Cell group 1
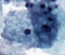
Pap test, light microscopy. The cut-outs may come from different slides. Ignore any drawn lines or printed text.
Finding: Gardnerella vaginalis (shift in flora suggestive of bacterial vaginosis)
Category: organism
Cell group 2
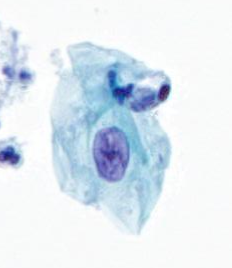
Finding: squamous cell(s) with repair
Category: non-neoplastic finding
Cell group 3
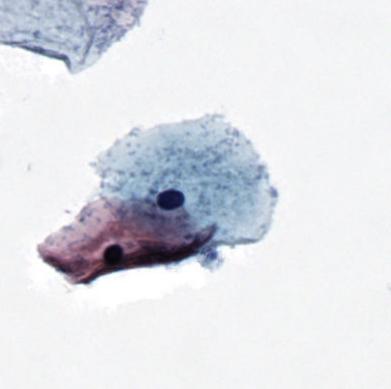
Finding: superficial squamous cell(s)
Category: normal cellular component
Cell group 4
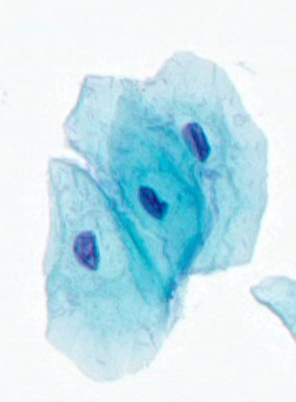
Finding: intermediate squamous cell(s)
Category: normal cellular component
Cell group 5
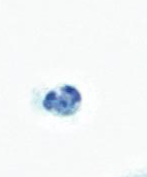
Finding: polymorphonuclear neutrophil(s)
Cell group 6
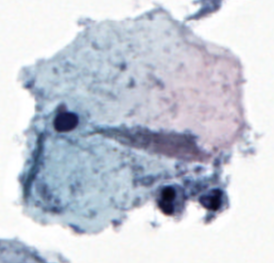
Finding: intermediate squamous cell(s)
Category: normal cellular component